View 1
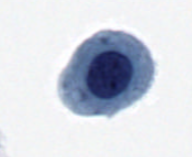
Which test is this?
Cervical cytology, Papanicolaou stain.
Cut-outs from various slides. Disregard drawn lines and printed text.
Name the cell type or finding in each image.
Seen here: squamous metaplasia (category: non-neoplastic finding).
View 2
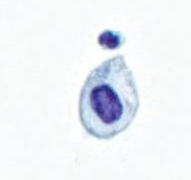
Atypical squamous cells, cannot exclude HSIL (ASC-H).
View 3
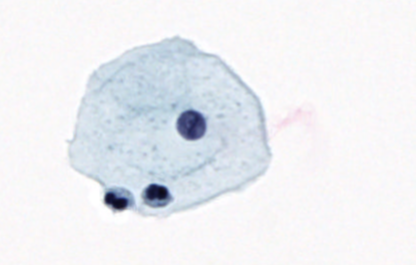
Intermediate squamous cell(s).
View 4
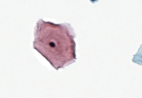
Superficial squamous cell(s). Category: normal cellular component.
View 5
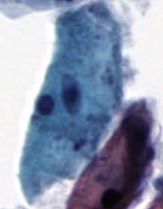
Intermediate squamous cell(s).